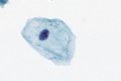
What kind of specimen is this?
Cervical cytology, Papanicolaou stain.
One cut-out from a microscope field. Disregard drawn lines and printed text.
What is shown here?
The finding here is intermediate squamous cell(s).